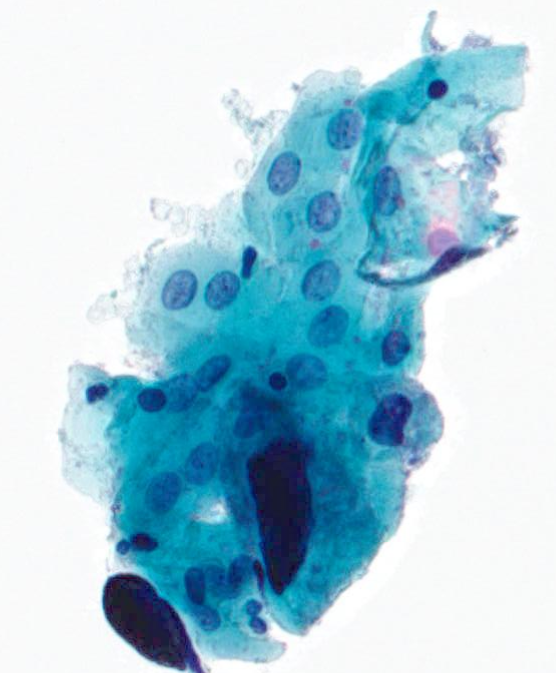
Papanicolaou-stained cervical cytology.
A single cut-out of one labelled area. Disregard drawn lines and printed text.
Finding: low-grade squamous intraepithelial lesion (LSIL)
Category: epithelial cell abnormality, squamous